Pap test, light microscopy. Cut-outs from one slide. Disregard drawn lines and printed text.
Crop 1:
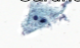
Finding: shift in flora suggestive of bacterial vaginosis
Category: organism
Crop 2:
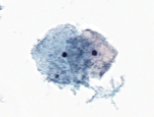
Finding: shift in flora suggestive of bacterial vaginosis
Category: organism
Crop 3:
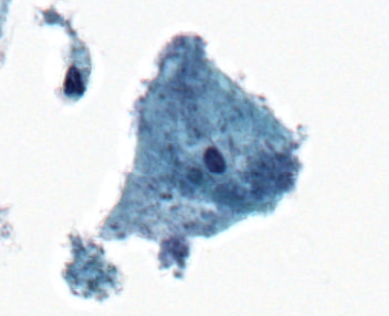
Finding: shift in flora suggestive of bacterial vaginosis
Category: organism
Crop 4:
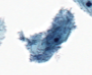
Finding: shift in flora suggestive of bacterial vaginosis
Category: organism
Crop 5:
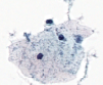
Finding: shift in flora suggestive of bacterial vaginosis
Category: organism